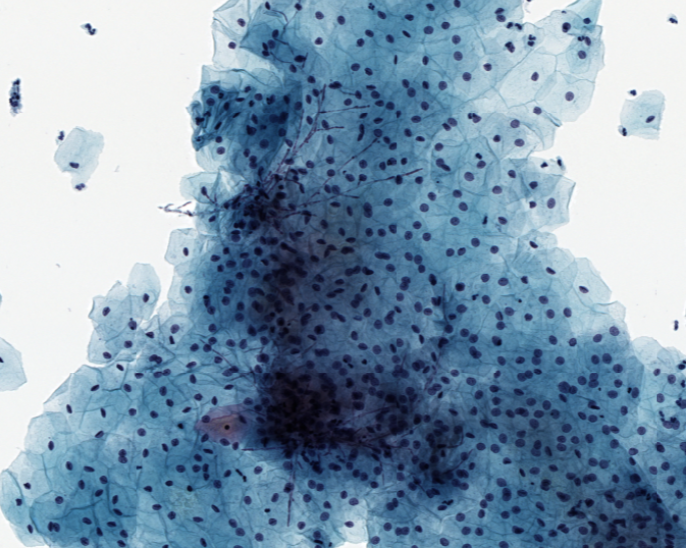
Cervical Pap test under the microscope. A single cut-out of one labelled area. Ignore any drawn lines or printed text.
Finding: Candida spp.
Category: organism